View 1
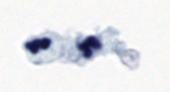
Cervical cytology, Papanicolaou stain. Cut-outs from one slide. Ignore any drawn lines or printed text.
Read as neutrophil(s).
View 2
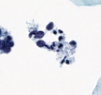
The finding here is neutrophil(s).
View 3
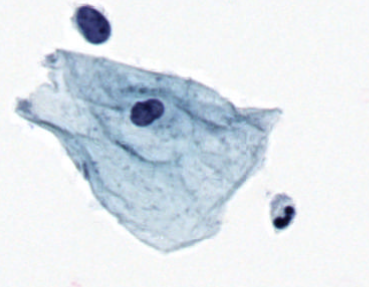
This shows intermediate squamous cell(s).
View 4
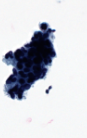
HSIL. Category: epithelial cell abnormality, squamous.
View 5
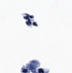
Interpretation: neutrophil(s).
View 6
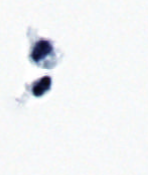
The finding here is neutrophil(s).